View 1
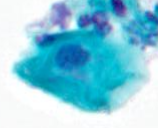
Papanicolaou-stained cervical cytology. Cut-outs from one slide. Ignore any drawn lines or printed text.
Seen here: squamous metaplasia (category: non-neoplastic finding).
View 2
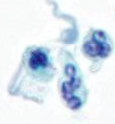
Neutrophil(s).
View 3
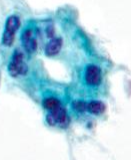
Read as neutrophil(s).
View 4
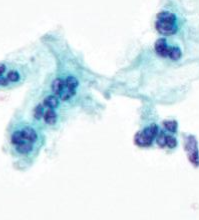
Neutrophil(s).
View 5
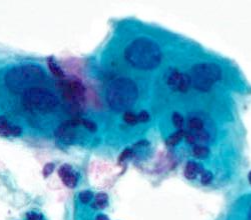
Seen here: squamous metaplasia (category: non-neoplastic finding).